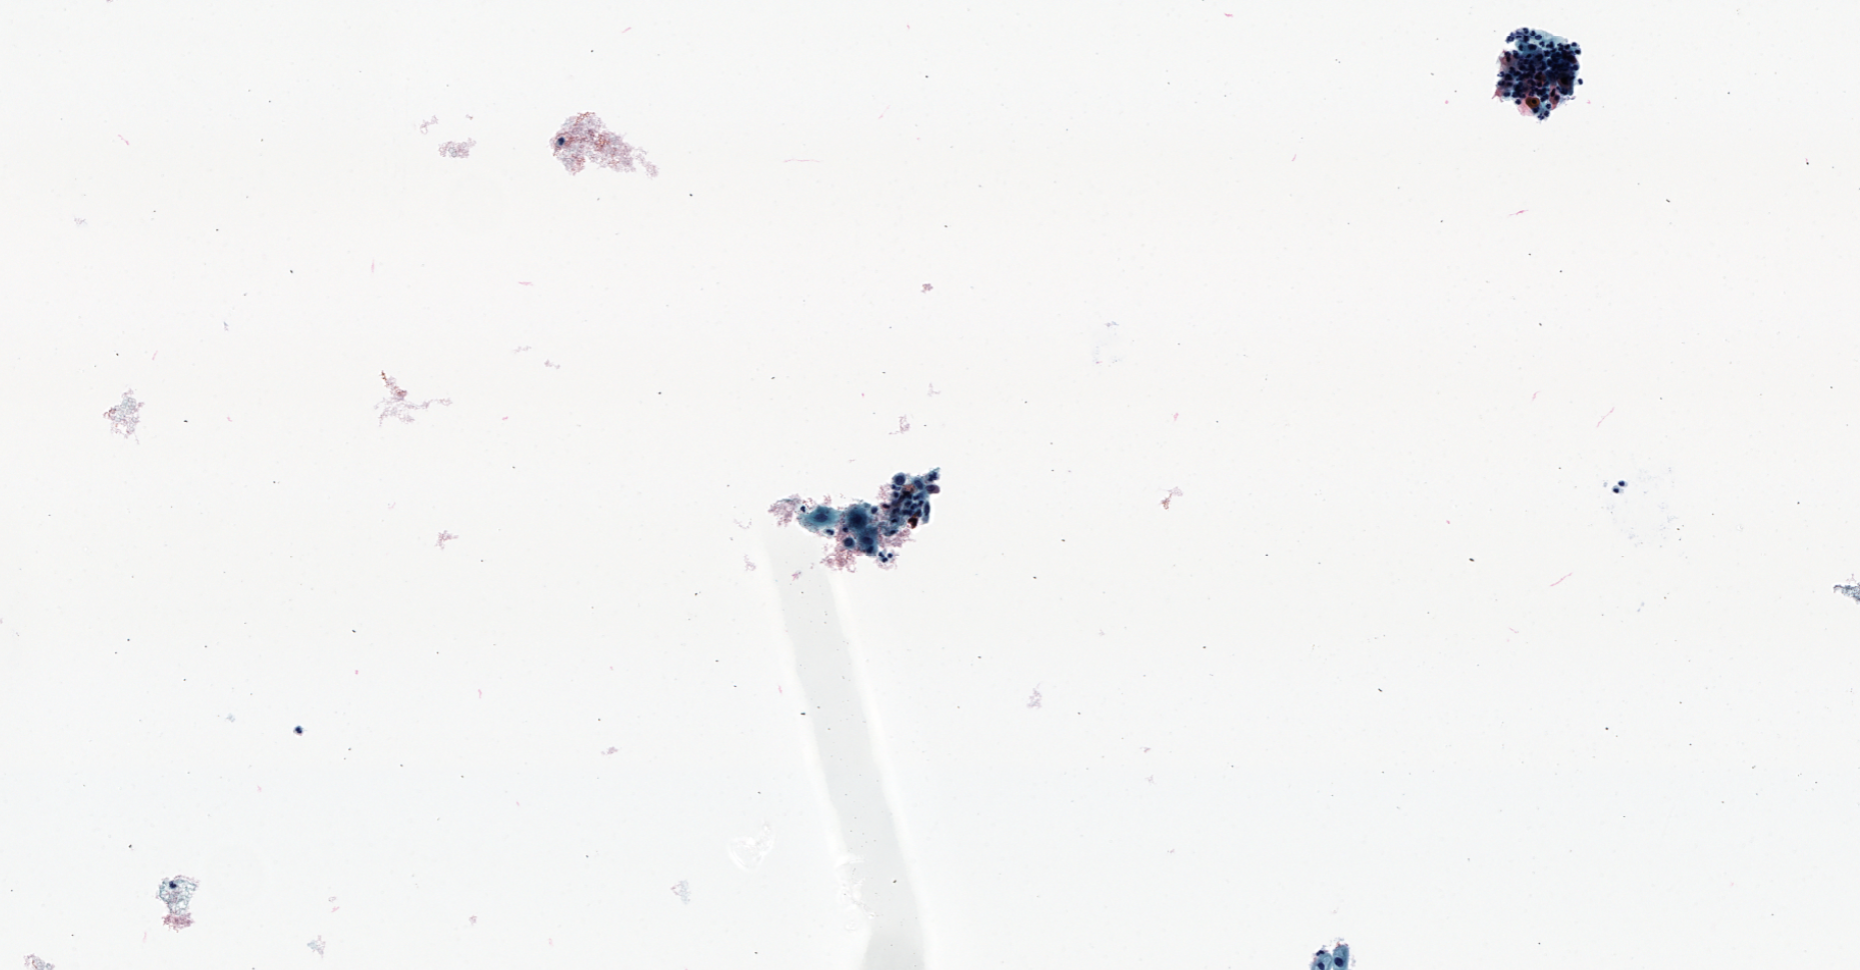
Cervical Pap test under the microscope.
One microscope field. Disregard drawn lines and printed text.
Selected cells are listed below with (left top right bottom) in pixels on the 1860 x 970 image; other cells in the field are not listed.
Atypical squamous cells, cannot exclude HSIL (ASC-H) at (1474 27 1613 144)